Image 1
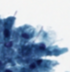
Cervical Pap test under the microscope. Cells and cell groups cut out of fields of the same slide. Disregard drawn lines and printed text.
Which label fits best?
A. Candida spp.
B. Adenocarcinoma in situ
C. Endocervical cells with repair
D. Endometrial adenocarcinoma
A. Candida spp.
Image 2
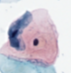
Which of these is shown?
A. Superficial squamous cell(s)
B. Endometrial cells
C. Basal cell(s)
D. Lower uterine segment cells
A. Superficial squamous cell(s)